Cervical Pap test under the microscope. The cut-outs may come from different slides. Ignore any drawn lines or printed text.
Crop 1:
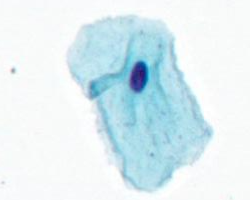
Superficial squamous cell(s). Category: normal cellular component.
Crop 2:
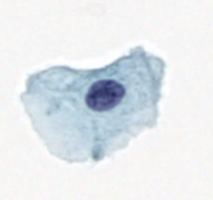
Intermediate squamous cell(s). Category: normal cellular component.
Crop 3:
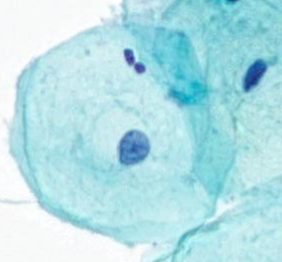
This shows intermediate squamous cell(s).
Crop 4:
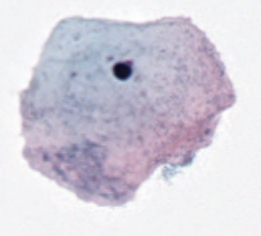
Superficial squamous cell(s). Category: normal cellular component.
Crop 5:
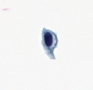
Seen here: atypical squamous cells, cannot exclude HSIL (ASC-H) (category: epithelial cell abnormality, squamous).
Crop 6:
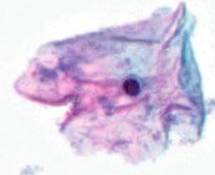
Superficial squamous cell(s). Category: normal cellular component.